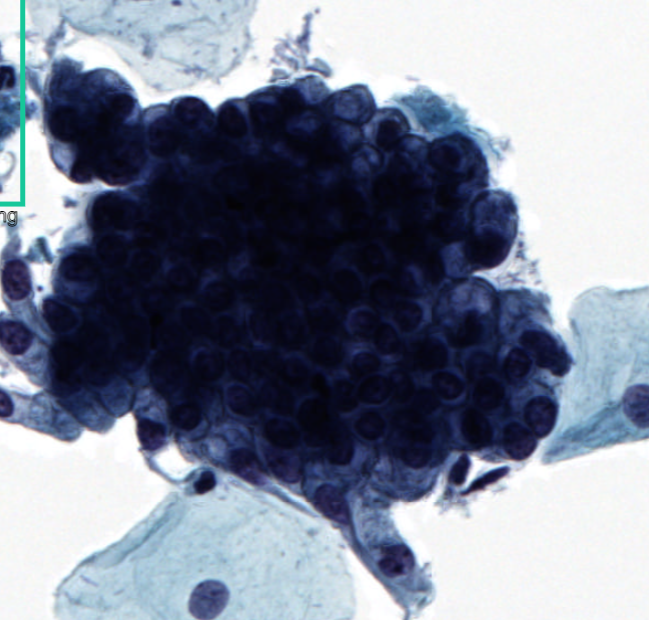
Cervical cytology, Papanicolaou stain.
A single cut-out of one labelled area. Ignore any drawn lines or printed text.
Finding: endocervical glandular cell(s)
Category: normal cellular component